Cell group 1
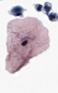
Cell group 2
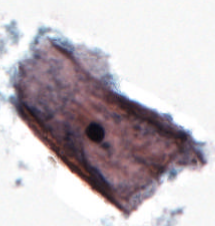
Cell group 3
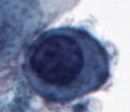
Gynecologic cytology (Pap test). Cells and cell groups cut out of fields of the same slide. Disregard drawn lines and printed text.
Cell group 1: superficial squamous cell(s)
Cell group 2: superficial squamous cell(s)
Cell group 3: ASC-H